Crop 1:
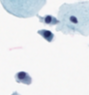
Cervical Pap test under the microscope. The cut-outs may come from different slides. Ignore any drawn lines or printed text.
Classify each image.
This shows squamous metaplasia.
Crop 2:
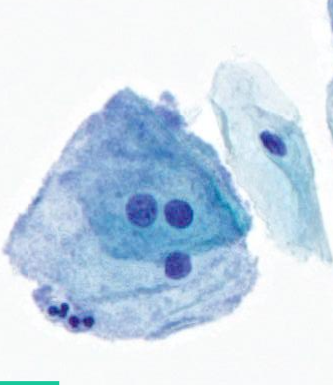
Shift in flora suggestive of bacterial vaginosis. Category: organism.